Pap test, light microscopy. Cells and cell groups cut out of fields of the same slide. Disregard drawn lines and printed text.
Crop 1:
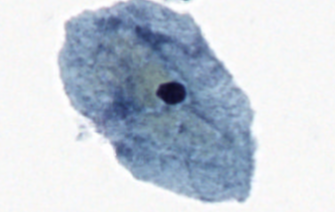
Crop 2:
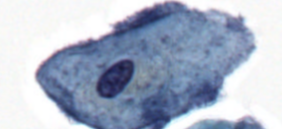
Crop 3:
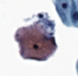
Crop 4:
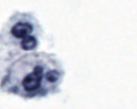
Crop 1: Gardnerella vaginalis (shift in flora suggestive of bacterial vaginosis)
Crop 2: intermediate squamous cell(s)
Crop 3: superficial squamous cell(s)
Crop 4: neutrophil(s)